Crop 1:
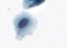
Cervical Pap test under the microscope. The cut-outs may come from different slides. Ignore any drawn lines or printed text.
The finding here is superficial squamous cell(s).
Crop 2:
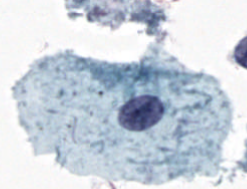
This shows intermediate squamous cell(s).
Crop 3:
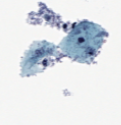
Seen here: shift in flora suggestive of bacterial vaginosis (category: organism).
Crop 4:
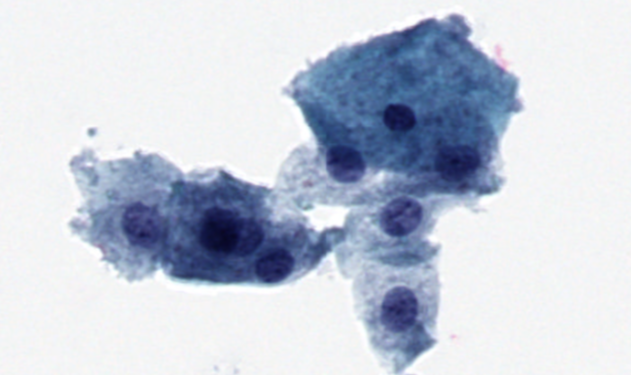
The finding here is shift in flora suggestive of bacterial vaginosis.
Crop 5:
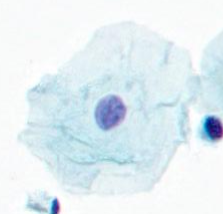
Interpretation: intermediate squamous cell(s).
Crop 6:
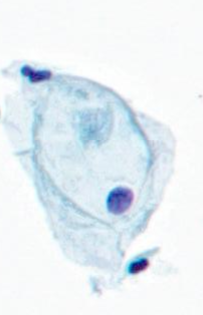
Interpretation: superficial squamous cell(s).